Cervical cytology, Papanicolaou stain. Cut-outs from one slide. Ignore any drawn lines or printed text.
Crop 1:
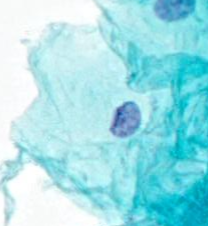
{"finding": "intermediate squamous cell(s)", "category": "normal cellular component"}
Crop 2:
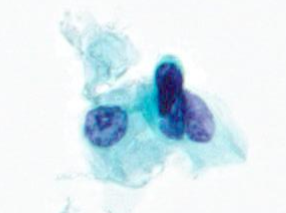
{"finding": "ASC-H", "category": "epithelial cell abnormality, squamous"}
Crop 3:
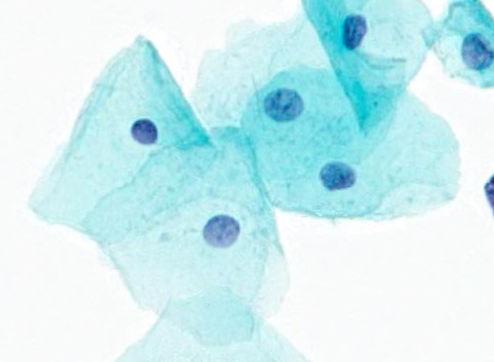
{"finding": "intermediate squamous cell(s)", "category": "normal cellular component"}
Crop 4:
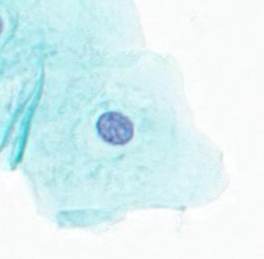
{"finding": "intermediate squamous cell(s)", "category": "normal cellular component"}
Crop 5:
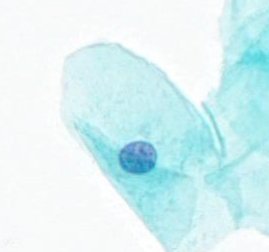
{"finding": "intermediate squamous cell(s)", "category": "normal cellular component"}
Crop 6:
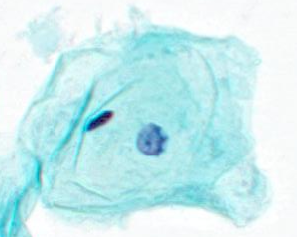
{"finding": "intermediate squamous cell(s)", "category": "normal cellular component"}